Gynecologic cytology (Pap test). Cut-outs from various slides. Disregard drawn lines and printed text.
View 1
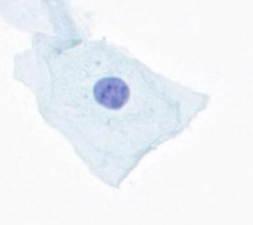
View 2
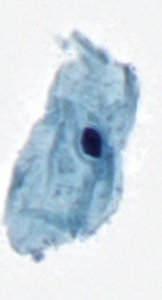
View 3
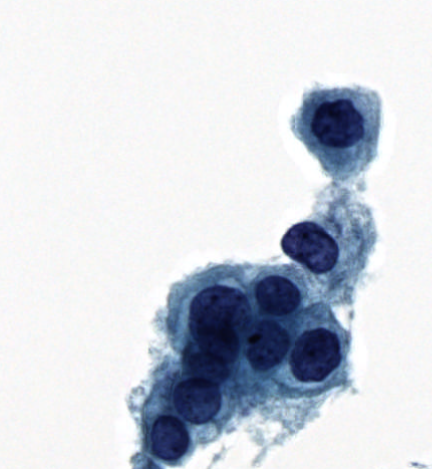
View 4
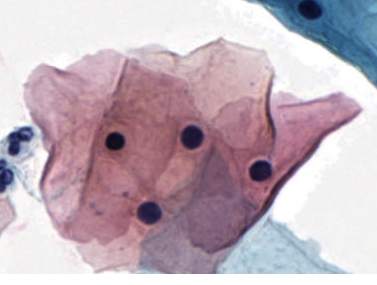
View 1: intermediate squamous cell(s)
View 2: superficial squamous cell(s)
View 3: low-grade squamous intraepithelial lesion (LSIL)
View 4: superficial squamous cell(s)